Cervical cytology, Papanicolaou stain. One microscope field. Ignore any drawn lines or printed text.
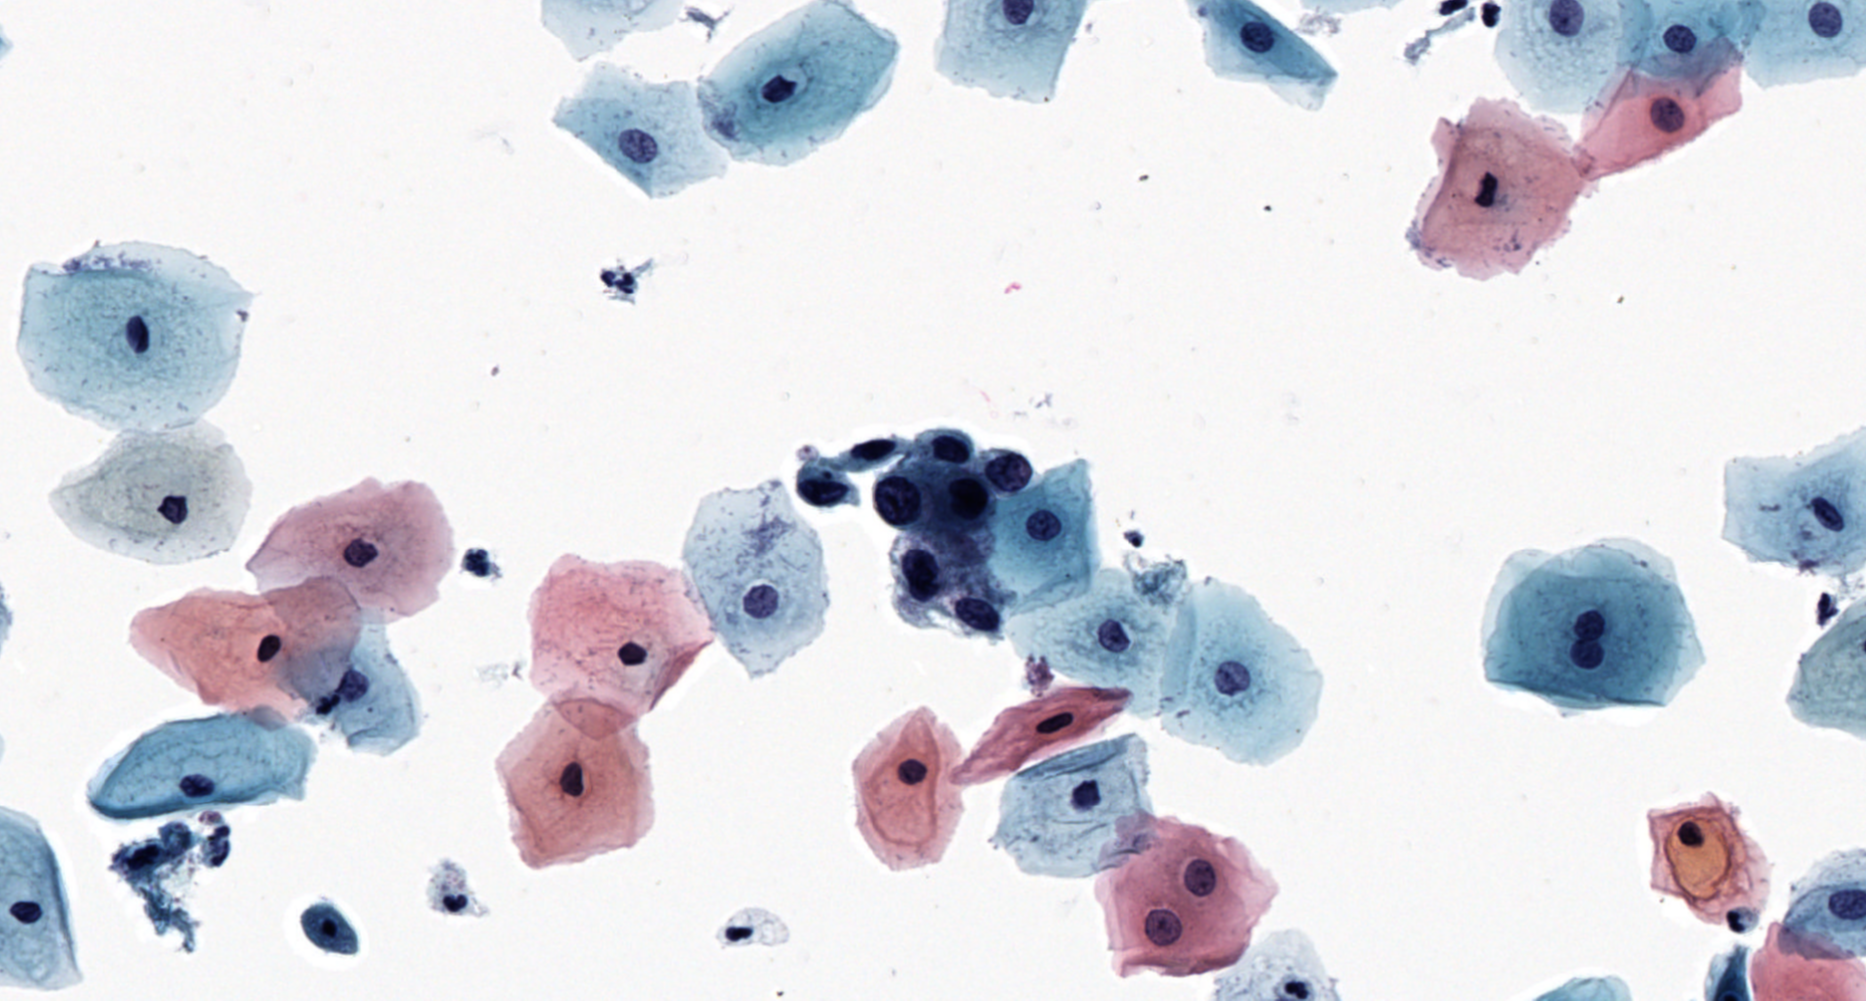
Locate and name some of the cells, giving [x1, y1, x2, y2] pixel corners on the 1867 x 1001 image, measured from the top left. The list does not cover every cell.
Superficial squamous cell(s) at [15, 215, 272, 441]
Superficial squamous cell(s) at [33, 395, 273, 589]
Superficial squamous cell(s) at [110, 549, 377, 732]
Superficial squamous cell(s) at [119, 472, 467, 742]
Squamous metaplasia at [278, 862, 417, 981]
Superficial squamous cell(s) at [474, 691, 682, 903]
Superficial squamous cell(s) at [496, 520, 723, 891]
Superficial squamous cell(s) at [520, 520, 733, 736]
High-grade squamous intraepithelial lesion (HSIL) at [764, 372, 1055, 647]
Atypical squamous cells of undetermined significance (ASC-US) at [820, 678, 1009, 889]
Superficial squamous cell(s) at [1375, 65, 1600, 289]
Atypical squamous cells of undetermined significance (ASC-US) at [1384, 40, 1762, 291]
Superficial squamous cell(s) at [1613, 752, 1813, 951]